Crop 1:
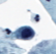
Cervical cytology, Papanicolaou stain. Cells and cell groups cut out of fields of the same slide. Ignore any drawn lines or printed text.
Finding: atypical squamous cells, cannot exclude HSIL (ASC-H)
Category: epithelial cell abnormality, squamous
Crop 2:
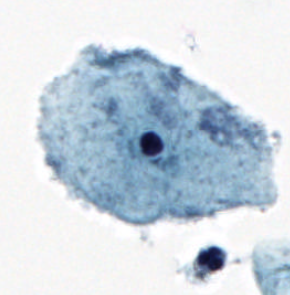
Finding: Gardnerella vaginalis (shift in flora suggestive of bacterial vaginosis)
Category: organism
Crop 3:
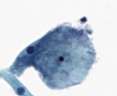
Finding: Gardnerella vaginalis (shift in flora suggestive of bacterial vaginosis)
Category: organism
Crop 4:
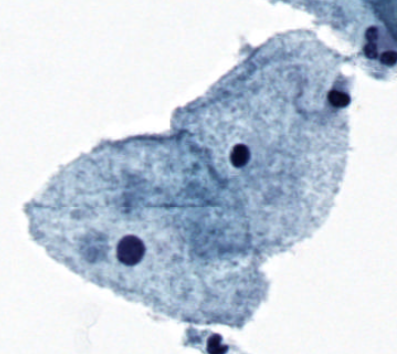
Finding: Gardnerella vaginalis (shift in flora suggestive of bacterial vaginosis)
Category: organism
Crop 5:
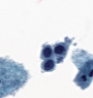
Finding: atypical squamous cells, cannot exclude HSIL (ASC-H)
Category: epithelial cell abnormality, squamous
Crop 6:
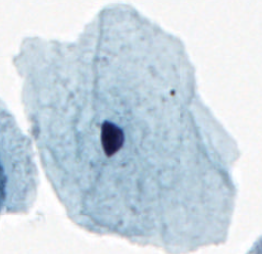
Finding: intermediate squamous cell(s)
Category: normal cellular component